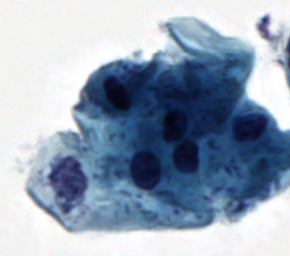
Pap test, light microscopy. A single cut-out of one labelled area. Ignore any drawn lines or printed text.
Seen here: intermediate squamous cell(s) (category: normal cellular component).